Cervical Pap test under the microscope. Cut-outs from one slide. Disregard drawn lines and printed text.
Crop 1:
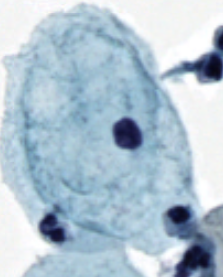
Seen here: intermediate squamous cell(s) (category: normal cellular component).
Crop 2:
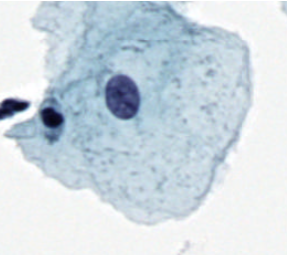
Read as intermediate squamous cell(s).